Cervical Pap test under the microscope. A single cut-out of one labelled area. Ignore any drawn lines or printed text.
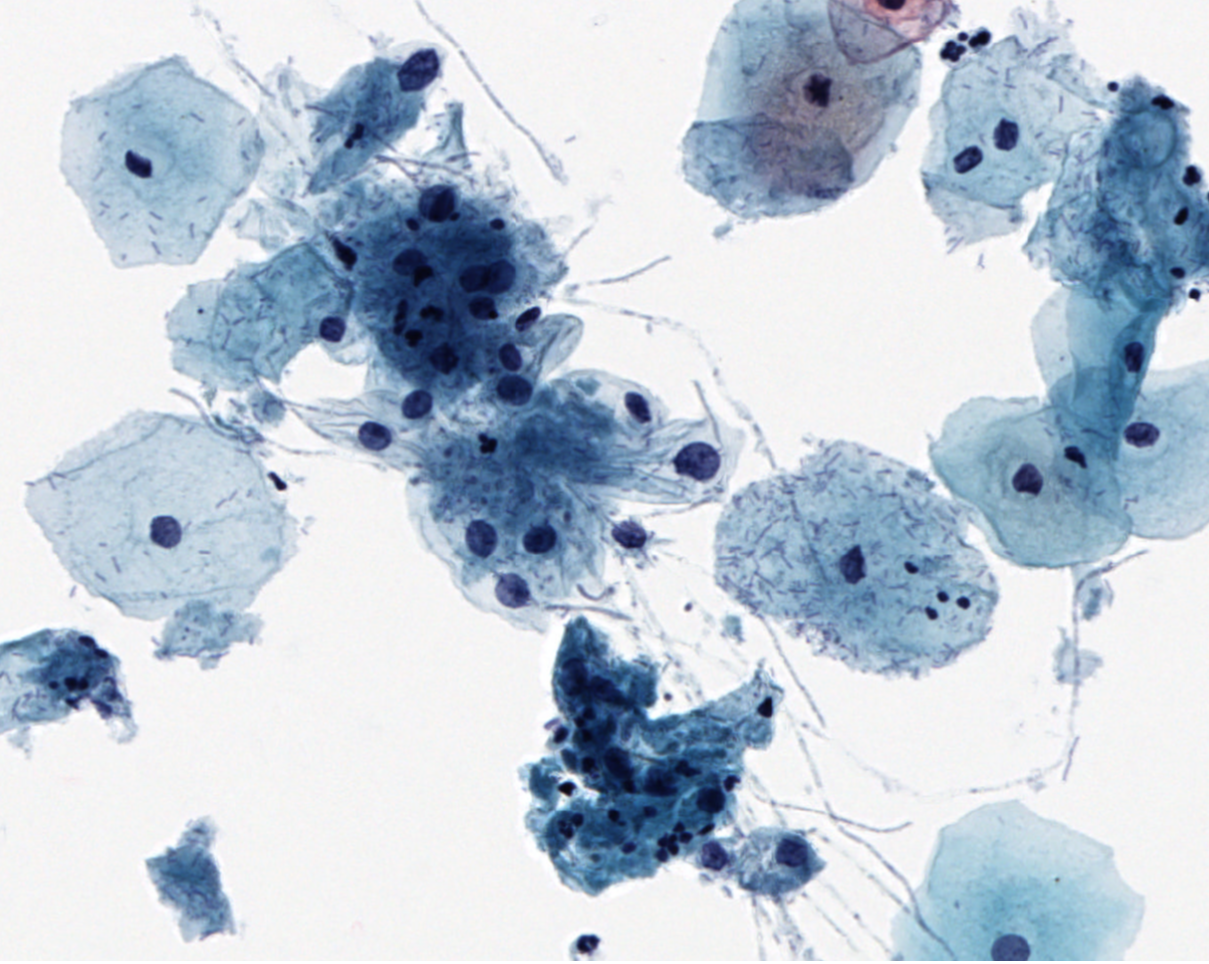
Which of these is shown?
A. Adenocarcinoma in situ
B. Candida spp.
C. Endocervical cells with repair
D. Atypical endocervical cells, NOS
B. Candida spp.